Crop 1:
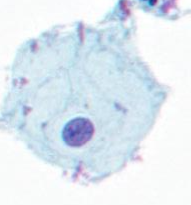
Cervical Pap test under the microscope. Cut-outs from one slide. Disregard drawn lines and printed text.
The finding here is intermediate squamous cell(s).
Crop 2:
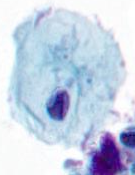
The finding here is intermediate squamous cell(s).
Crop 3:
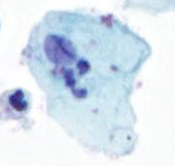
Read as intermediate squamous cell(s).
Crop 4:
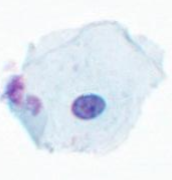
Intermediate squamous cell(s). Category: normal cellular component.
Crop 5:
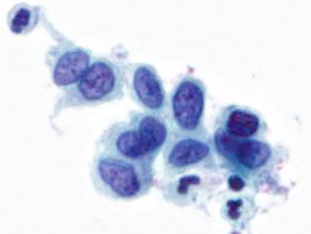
Interpretation: HSIL.